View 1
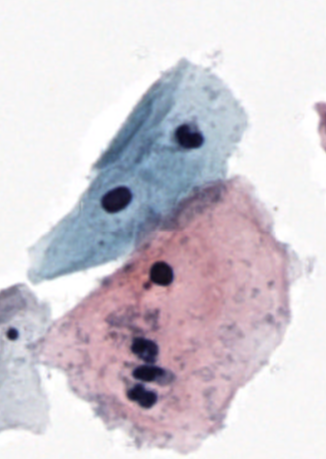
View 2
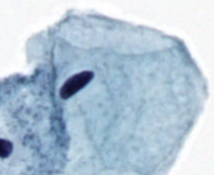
Gynecologic cytology (Pap test).
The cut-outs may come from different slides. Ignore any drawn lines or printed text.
View 1: superficial squamous cell(s)
View 2: superficial squamous cell(s)